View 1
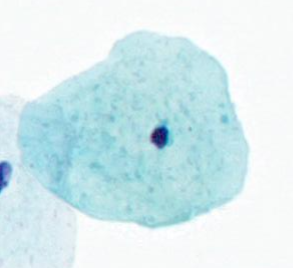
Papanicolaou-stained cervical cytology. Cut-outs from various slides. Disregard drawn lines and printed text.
This shows superficial squamous cell(s).
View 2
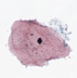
The finding here is superficial squamous cell(s).
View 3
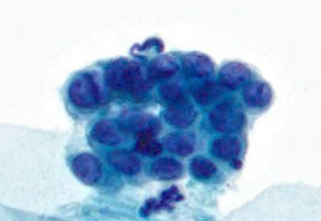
Seen here: endocervical cell(s) (category: normal cellular component).
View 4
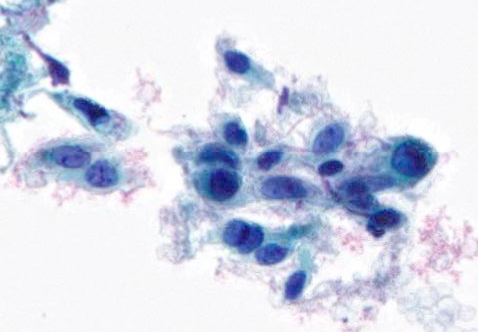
The finding here is high-grade squamous intraepithelial lesion (HSIL).
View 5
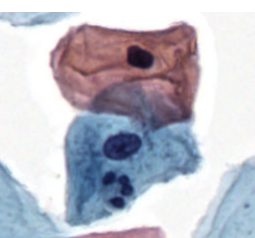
Intermediate squamous cell(s).
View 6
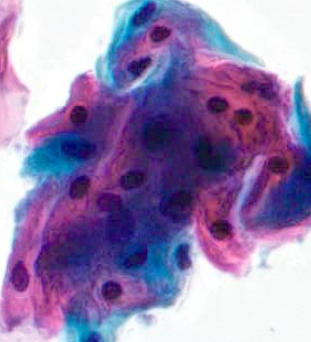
Keratotic change. Category: non-neoplastic finding.
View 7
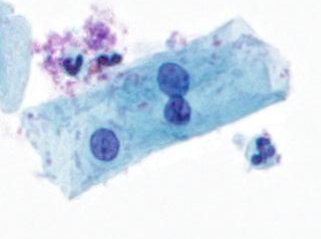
Read as intermediate squamous cell(s).
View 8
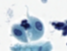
Squamous metaplasia.